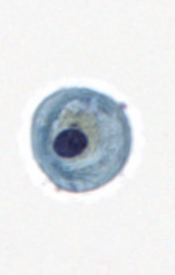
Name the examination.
Pap test, light microscopy.
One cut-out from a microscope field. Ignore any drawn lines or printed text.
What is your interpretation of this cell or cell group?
Interpretation: parabasal cell(s).